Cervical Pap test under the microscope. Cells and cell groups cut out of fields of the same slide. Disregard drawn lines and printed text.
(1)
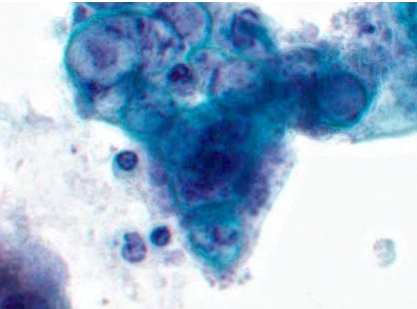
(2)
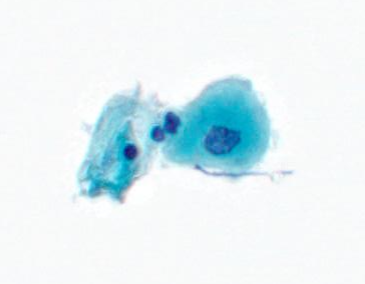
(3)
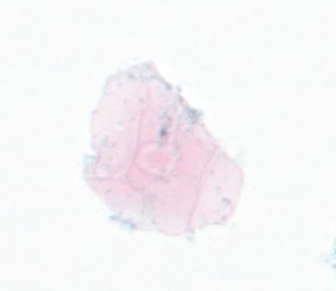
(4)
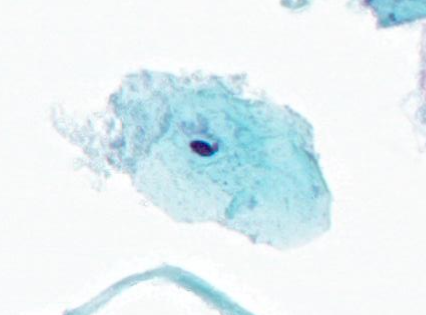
Image 1: HSV-infected cell(s)
Image 2: intermediate squamous cell(s)
Image 3: superficial squamous cell(s)
Image 4: superficial squamous cell(s)